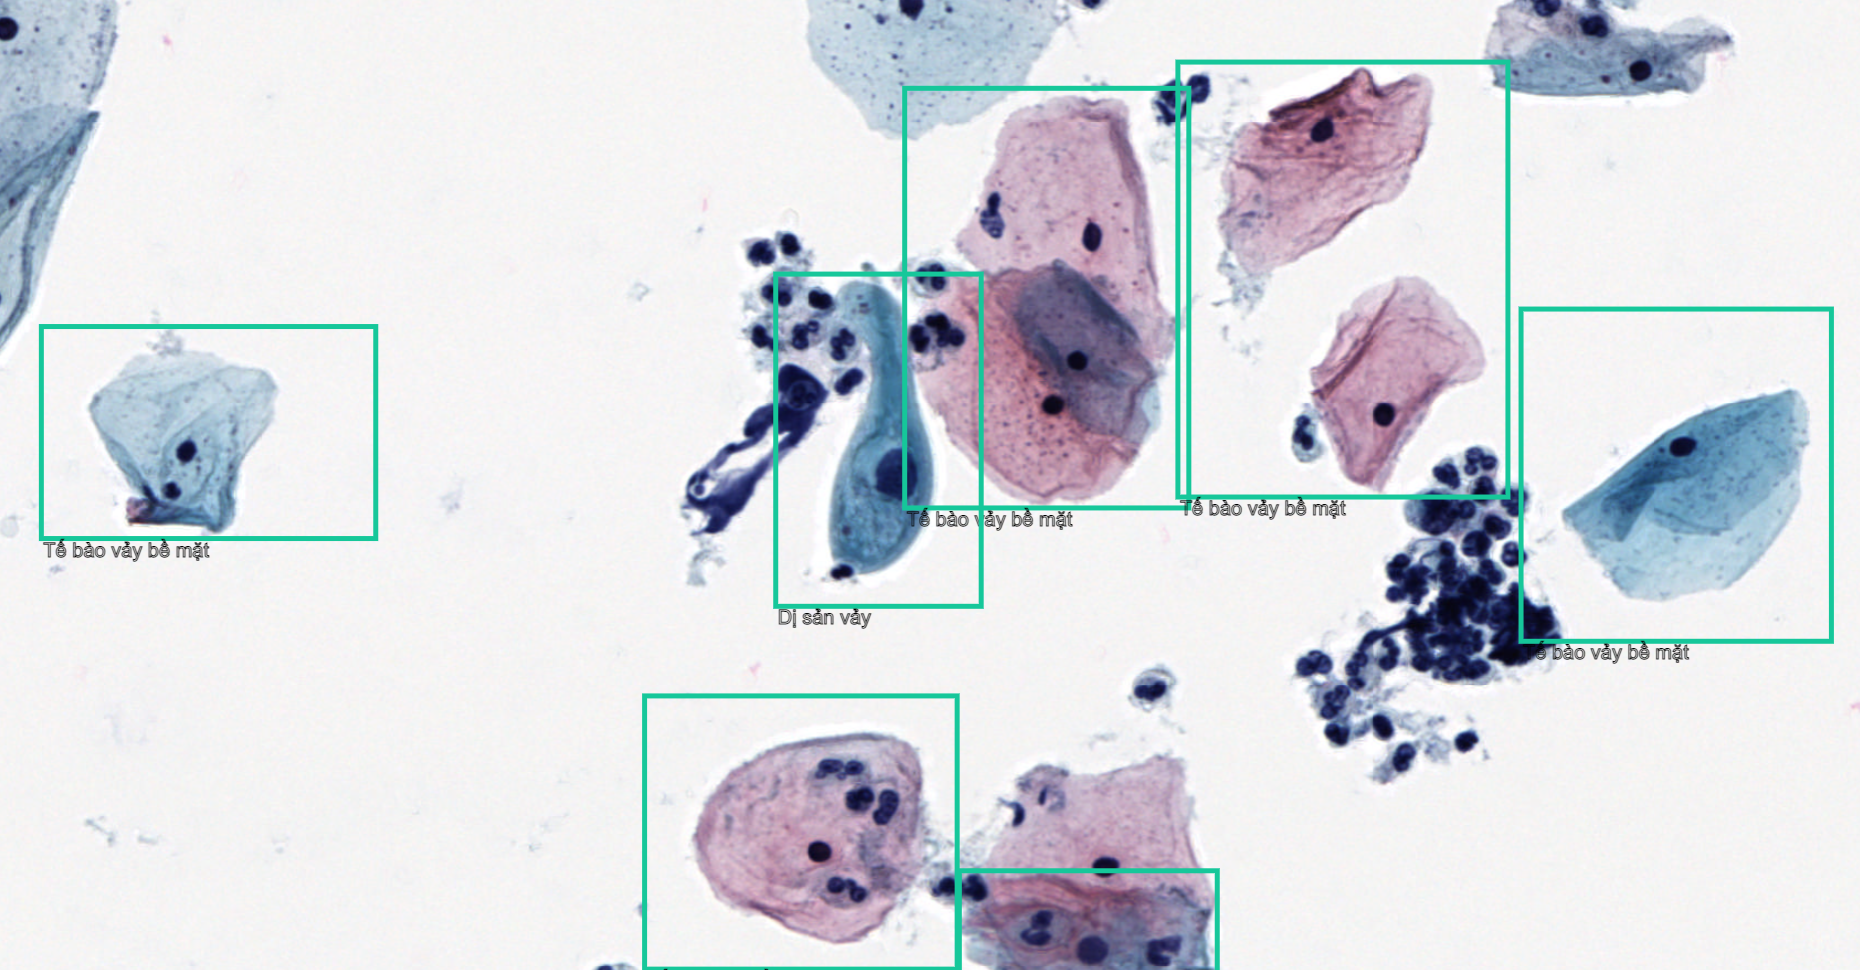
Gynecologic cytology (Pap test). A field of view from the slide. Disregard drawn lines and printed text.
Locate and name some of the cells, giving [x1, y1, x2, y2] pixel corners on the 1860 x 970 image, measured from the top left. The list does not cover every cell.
1. Superficial squamous cell(s): [41, 327, 376, 539]
2. Superficial squamous cell(s): [645, 696, 957, 969]
3. Polymorphonuclear neutrophil(s): [688, 174, 885, 412]
4. Squamous metaplasia: [776, 274, 981, 606]
5. Polymorphonuclear neutrophil(s): [843, 219, 986, 383]
6. Polymorphonuclear neutrophil(s): [1095, 657, 1215, 751]
7. Polymorphonuclear neutrophil(s): [1106, 47, 1219, 139]
8. Superficial squamous cell(s): [1178, 62, 1508, 497]
9. Polymorphonuclear neutrophil(s): [1261, 608, 1490, 803]
10. Superficial squamous cell(s): [1521, 309, 1831, 641]